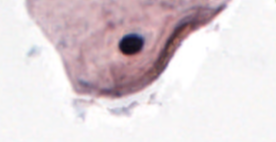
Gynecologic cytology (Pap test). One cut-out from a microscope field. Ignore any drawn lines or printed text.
Interpretation: superficial squamous cell(s).